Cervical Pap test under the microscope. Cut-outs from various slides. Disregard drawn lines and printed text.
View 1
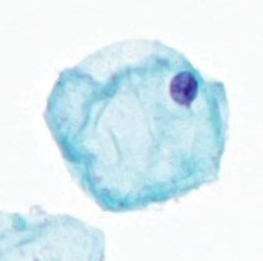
Intermediate squamous cell(s). Category: normal cellular component.
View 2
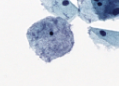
Gardnerella vaginalis (shift in flora suggestive of bacterial vaginosis).
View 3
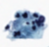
Interpretation: neutrophil(s).
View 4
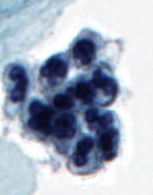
The finding here is neutrophil(s).
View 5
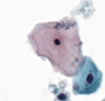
Superficial squamous cell(s).